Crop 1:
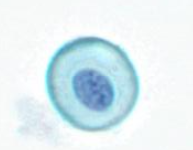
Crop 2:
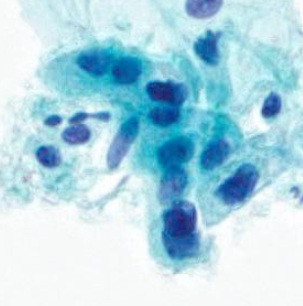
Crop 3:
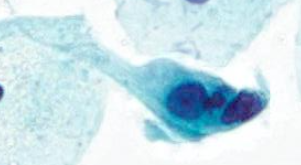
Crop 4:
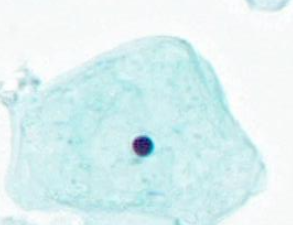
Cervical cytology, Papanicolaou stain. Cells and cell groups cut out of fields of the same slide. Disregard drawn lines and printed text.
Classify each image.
Crop 1: squamous metaplasia
Crop 2: ASC-H
Crop 3: squamous metaplasia
Crop 4: superficial squamous cell(s)